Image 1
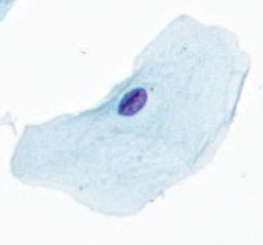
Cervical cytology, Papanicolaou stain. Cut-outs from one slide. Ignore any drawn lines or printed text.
Finding: intermediate squamous cell(s)
Category: normal cellular component
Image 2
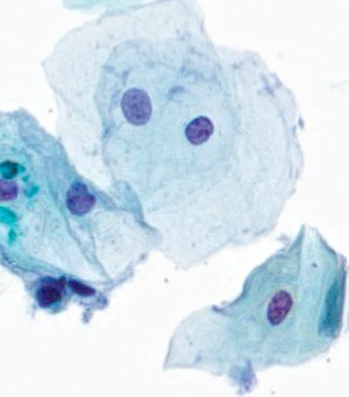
Finding: intermediate squamous cell(s)
Category: normal cellular component
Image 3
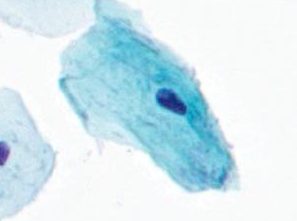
Finding: intermediate squamous cell(s)
Category: normal cellular component
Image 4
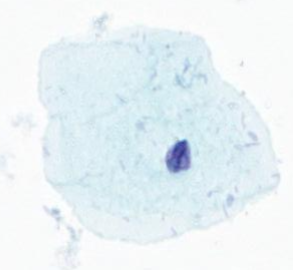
Finding: intermediate squamous cell(s)
Category: normal cellular component
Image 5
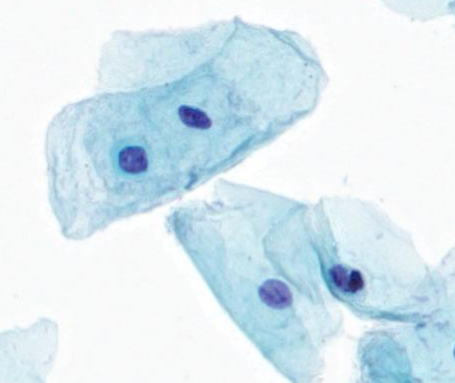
Finding: intermediate squamous cell(s)
Category: normal cellular component
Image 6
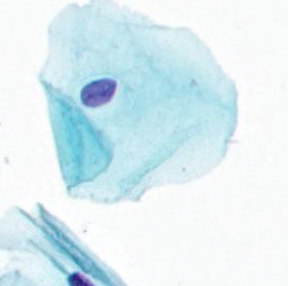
Finding: intermediate squamous cell(s)
Category: normal cellular component